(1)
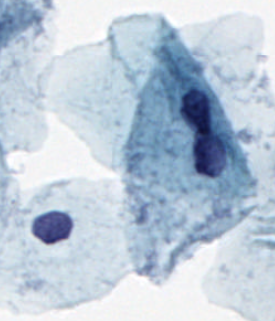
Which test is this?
Cervical Pap test under the microscope.
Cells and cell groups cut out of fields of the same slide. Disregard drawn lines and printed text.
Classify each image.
Read as intermediate squamous cell(s).
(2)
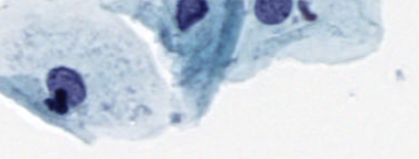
The finding here is intermediate squamous cell(s).
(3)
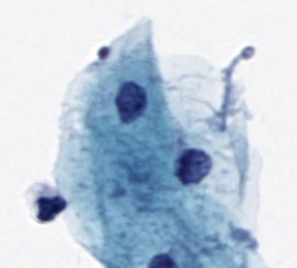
Read as Candida spp.
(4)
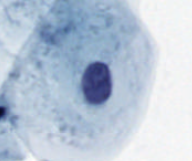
Intermediate squamous cell(s). Category: normal cellular component.